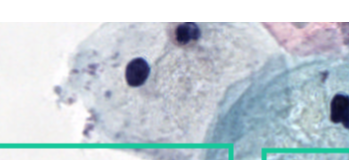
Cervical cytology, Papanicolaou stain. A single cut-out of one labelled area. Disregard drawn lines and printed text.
Finding: superficial squamous cell(s)
Category: normal cellular component